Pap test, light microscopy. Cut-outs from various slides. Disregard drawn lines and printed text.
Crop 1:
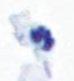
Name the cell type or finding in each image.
Interpretation: neutrophil(s).
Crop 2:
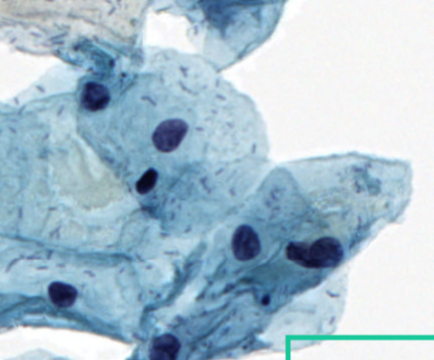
Read as intermediate squamous cell(s).
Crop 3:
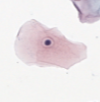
This shows superficial squamous cell(s).
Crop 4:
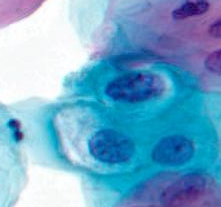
LSIL. Category: epithelial cell abnormality, squamous.
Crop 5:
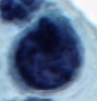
Seen here: atypical squamous cells, cannot exclude HSIL (ASC-H) (category: epithelial cell abnormality, squamous).
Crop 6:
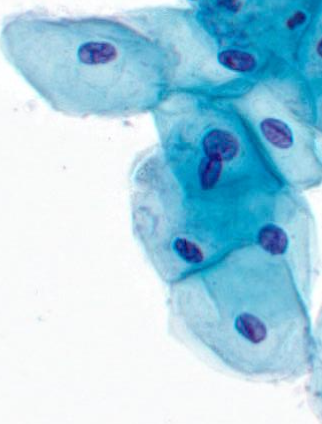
The finding here is intermediate squamous cell(s).
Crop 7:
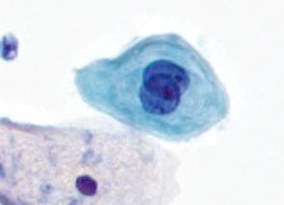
This shows LSIL.
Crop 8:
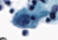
Interpretation: LSIL.